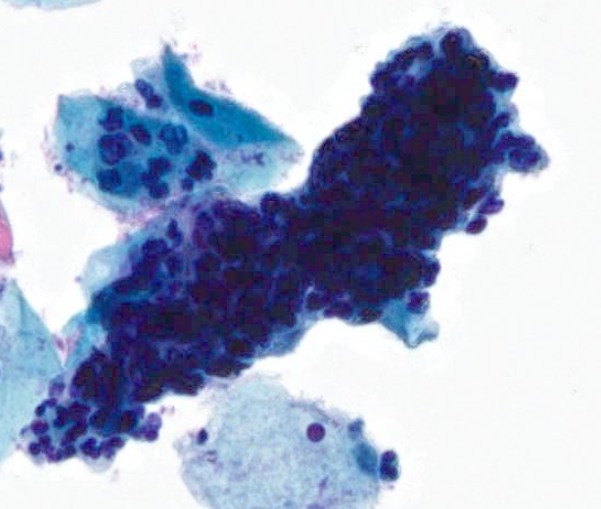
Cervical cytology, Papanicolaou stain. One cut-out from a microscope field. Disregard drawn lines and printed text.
Interpretation: endometrial cells.